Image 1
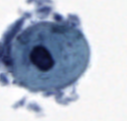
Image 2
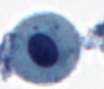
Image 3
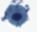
Cervical cytology, Papanicolaou stain.
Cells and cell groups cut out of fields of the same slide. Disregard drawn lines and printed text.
Image 1: parabasal cell(s)
Image 2: parabasal cell(s)
Image 3: parabasal cell(s)